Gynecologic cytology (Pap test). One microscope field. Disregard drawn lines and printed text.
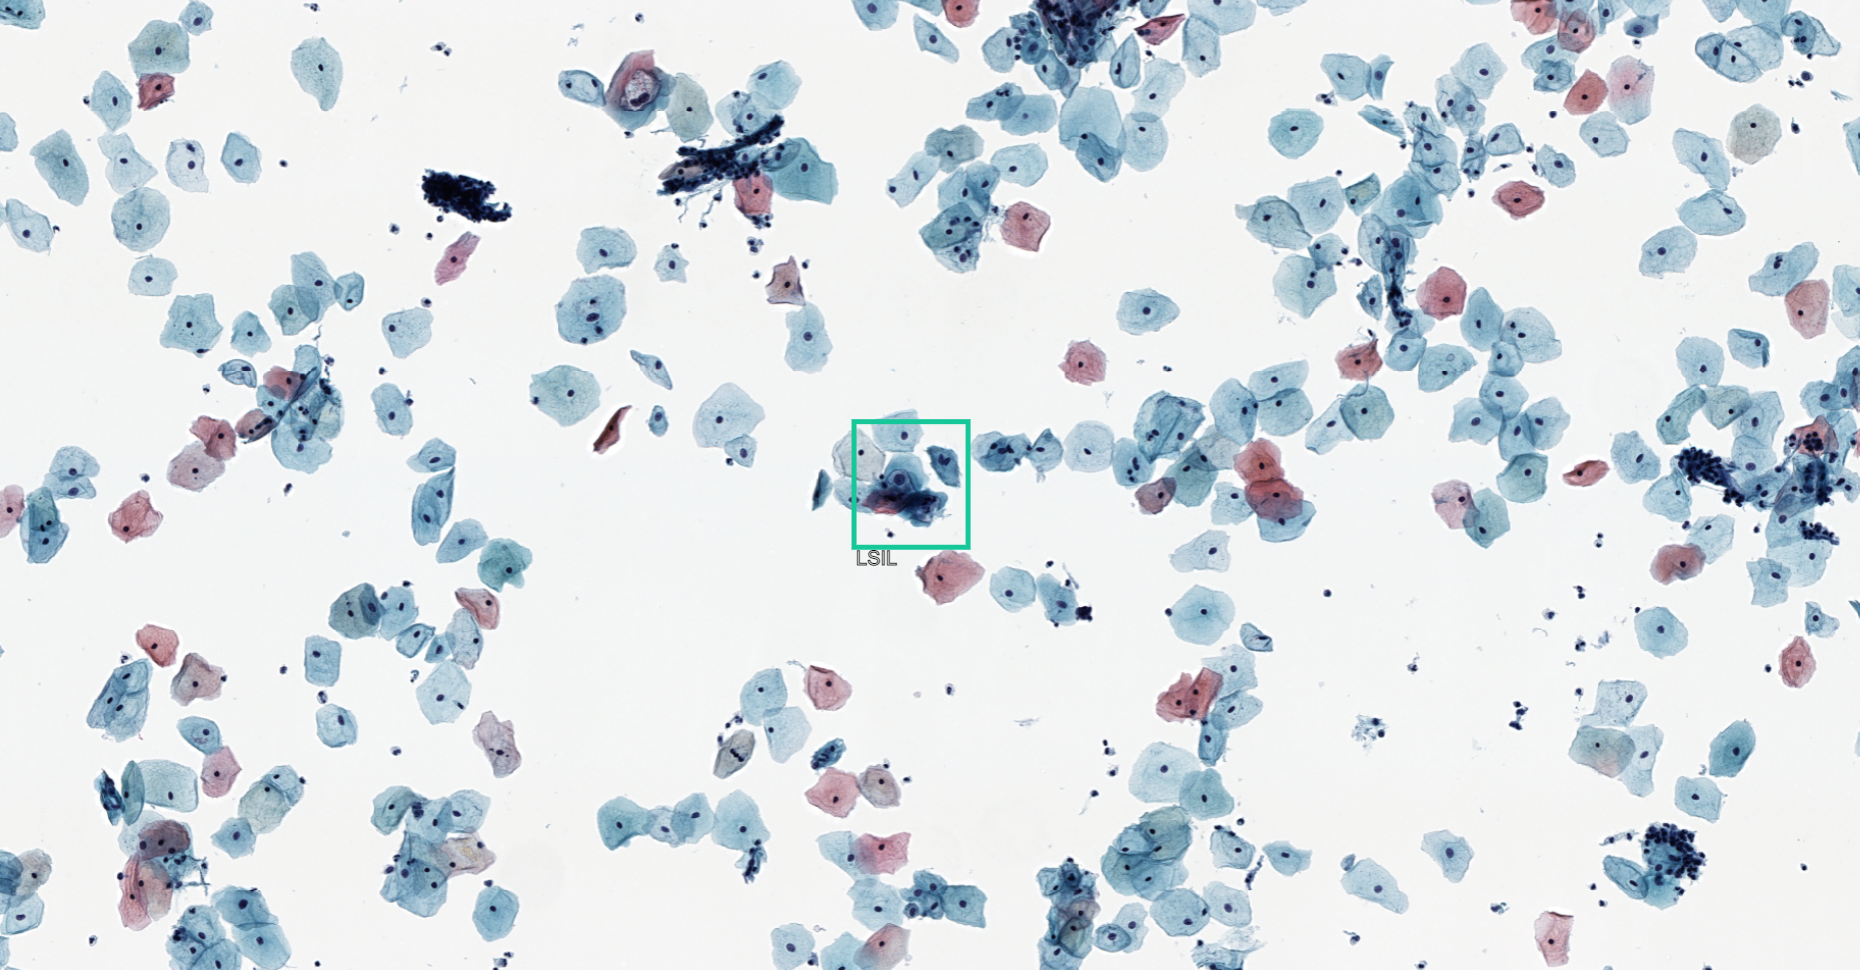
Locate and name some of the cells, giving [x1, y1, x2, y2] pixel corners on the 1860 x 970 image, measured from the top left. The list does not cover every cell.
- [518, 231, 659, 378]: intermediate squamous cell(s)
- [854, 422, 968, 547]: low-grade squamous intraepithelial lesion (LSIL)
- [955, 46, 1205, 188]: intermediate squamous cell(s)
- [1102, 396, 1206, 492]: intermediate squamous cell(s)
- [1453, 328, 1545, 472]: intermediate squamous cell(s)